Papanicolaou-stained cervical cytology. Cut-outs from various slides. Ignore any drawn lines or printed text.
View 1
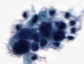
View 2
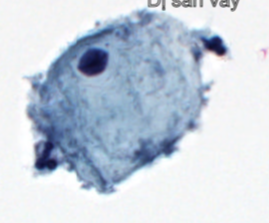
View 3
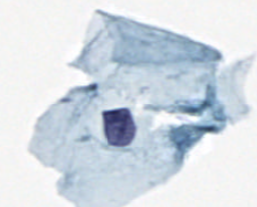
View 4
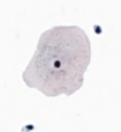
View 1: ASC-H
View 2: intermediate squamous cell(s)
View 3: intermediate squamous cell(s)
View 4: superficial squamous cell(s)